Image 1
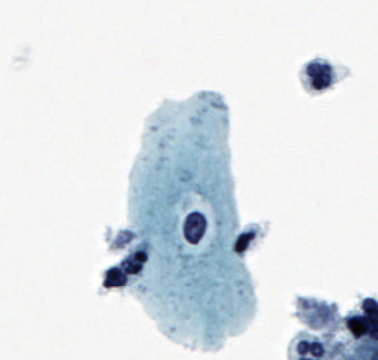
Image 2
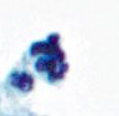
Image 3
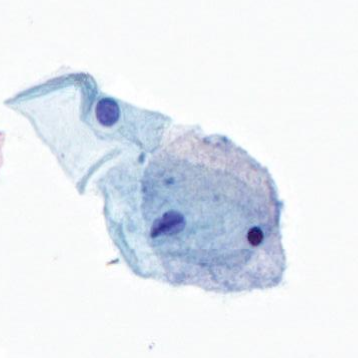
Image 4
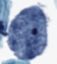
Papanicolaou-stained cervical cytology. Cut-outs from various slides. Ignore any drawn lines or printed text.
Image 1: intermediate squamous cell(s)
Image 2: polymorphonuclear neutrophil(s)
Image 3: intermediate squamous cell(s)
Image 4: Gardnerella vaginalis